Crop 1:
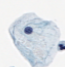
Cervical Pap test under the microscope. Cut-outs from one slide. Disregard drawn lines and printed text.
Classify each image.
Seen here: intermediate squamous cell(s) (category: normal cellular component).
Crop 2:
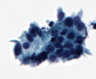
Interpretation: endocervical glandular cell(s).